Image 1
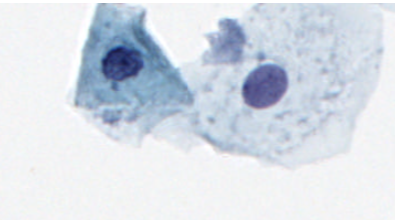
Cervical Pap test under the microscope.
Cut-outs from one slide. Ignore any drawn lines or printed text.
{"finding": "intermediate squamous cell(s)", "category": "normal cellular component"}
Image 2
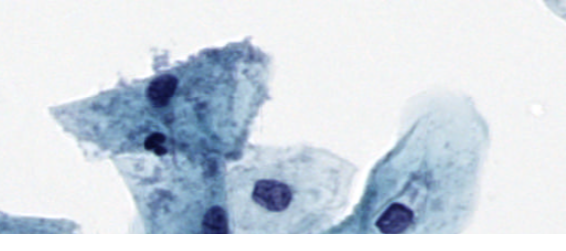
{"finding": "intermediate squamous cell(s)", "category": "normal cellular component"}
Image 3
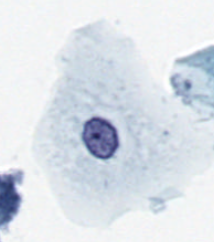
{"finding": "intermediate squamous cell(s)", "category": "normal cellular component"}
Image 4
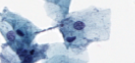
{"finding": "Candida spp.", "category": "organism"}
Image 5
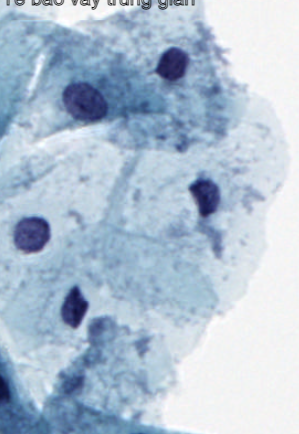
{"finding": "intermediate squamous cell(s)", "category": "normal cellular component"}